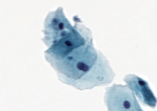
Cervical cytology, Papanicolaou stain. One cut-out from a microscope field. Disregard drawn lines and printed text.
Read as intermediate squamous cell(s).